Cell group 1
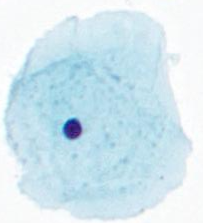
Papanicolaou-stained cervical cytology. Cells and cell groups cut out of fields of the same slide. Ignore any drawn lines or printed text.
{"finding": "superficial squamous cell(s)", "category": "normal cellular component"}
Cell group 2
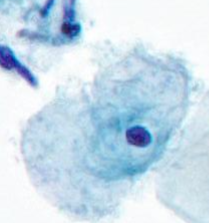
{"finding": "superficial squamous cell(s)", "category": "normal cellular component"}
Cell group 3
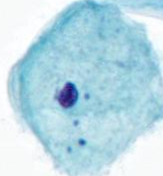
{"finding": "superficial squamous cell(s)", "category": "normal cellular component"}
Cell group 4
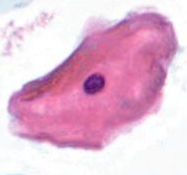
{"finding": "superficial squamous cell(s)", "category": "normal cellular component"}
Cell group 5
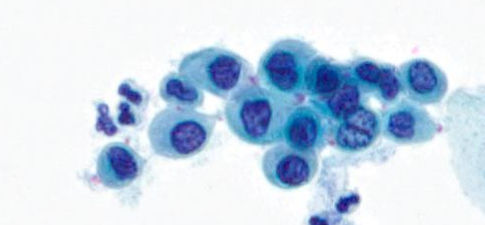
{"finding": "HSIL", "category": "epithelial cell abnormality, squamous"}
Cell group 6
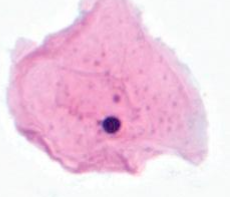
{"finding": "superficial squamous cell(s)", "category": "normal cellular component"}